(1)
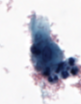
Cervical Pap test under the microscope.
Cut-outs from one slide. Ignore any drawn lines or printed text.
Finding: shift in flora suggestive of bacterial vaginosis
Category: organism
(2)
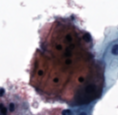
Finding: shift in flora suggestive of bacterial vaginosis
Category: organism
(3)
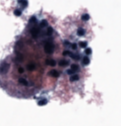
Finding: shift in flora suggestive of bacterial vaginosis
Category: organism
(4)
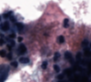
Finding: shift in flora suggestive of bacterial vaginosis
Category: organism
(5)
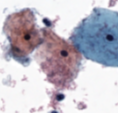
Finding: shift in flora suggestive of bacterial vaginosis
Category: organism
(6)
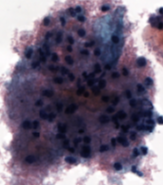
Finding: shift in flora suggestive of bacterial vaginosis
Category: organism
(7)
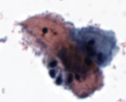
Finding: shift in flora suggestive of bacterial vaginosis
Category: organism
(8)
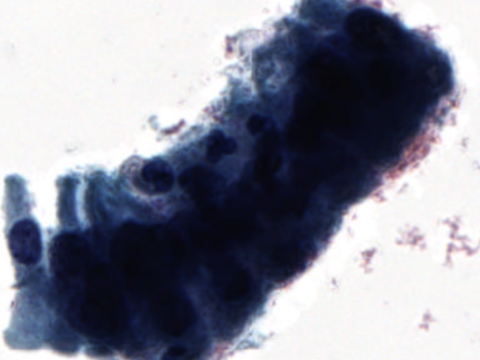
Finding: endocervical glandular cell(s)
Category: normal cellular component